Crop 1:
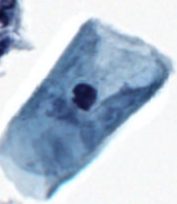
Pap test, light microscopy.
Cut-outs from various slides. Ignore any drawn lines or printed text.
Superficial squamous cell(s).
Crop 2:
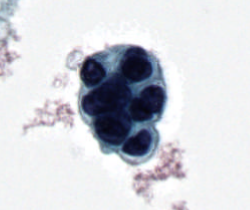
Atypical glandular cells, not otherwise specified (AGC-NOS). Category: epithelial cell abnormality, glandular.
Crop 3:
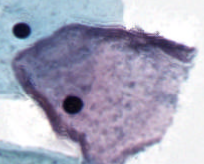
Seen here: superficial squamous cell(s) (category: normal cellular component).
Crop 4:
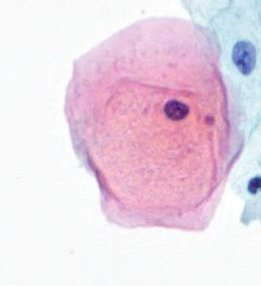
Superficial squamous cell(s).
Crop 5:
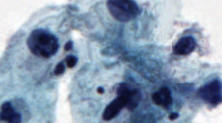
Read as intermediate squamous cell(s).
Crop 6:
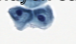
This shows squamous metaplasia.
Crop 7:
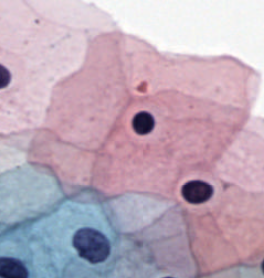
Intermediate squamous cell(s). Category: normal cellular component.
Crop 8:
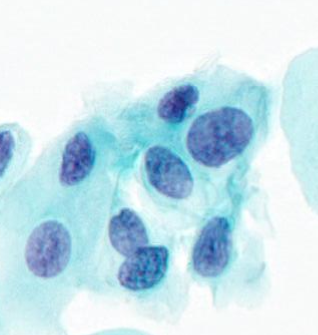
Seen here: atypical squamous cells, cannot exclude HSIL (ASC-H) (category: epithelial cell abnormality, squamous).